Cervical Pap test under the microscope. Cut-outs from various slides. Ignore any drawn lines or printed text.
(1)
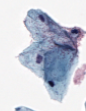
{"finding": "intermediate squamous cell(s)", "category": "normal cellular component"}
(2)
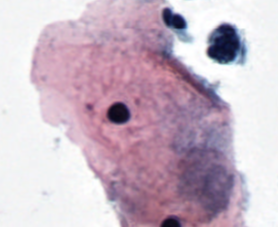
{"finding": "superficial squamous cell(s)", "category": "normal cellular component"}